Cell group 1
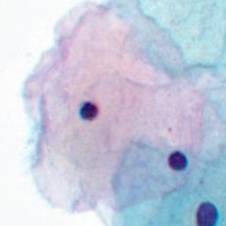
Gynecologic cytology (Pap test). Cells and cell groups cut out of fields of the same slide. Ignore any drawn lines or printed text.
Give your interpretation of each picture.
This shows superficial squamous cell(s).
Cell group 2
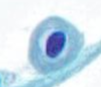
This shows ASC-H.
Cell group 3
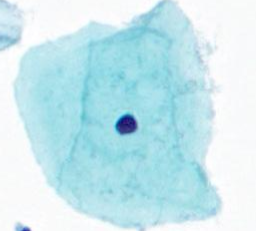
Interpretation: superficial squamous cell(s).
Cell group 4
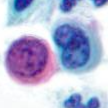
The finding here is high-grade squamous intraepithelial lesion (HSIL).
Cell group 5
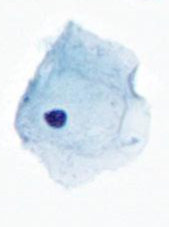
Superficial squamous cell(s). Category: normal cellular component.